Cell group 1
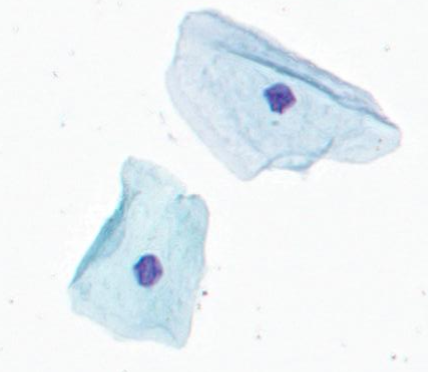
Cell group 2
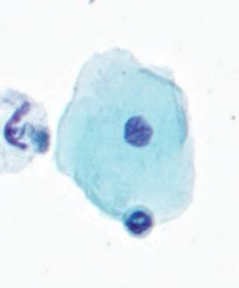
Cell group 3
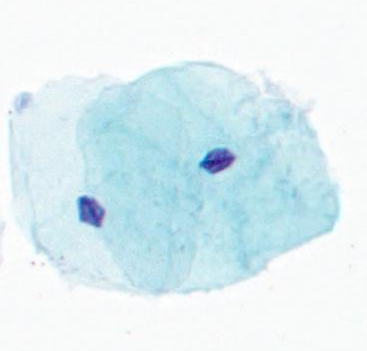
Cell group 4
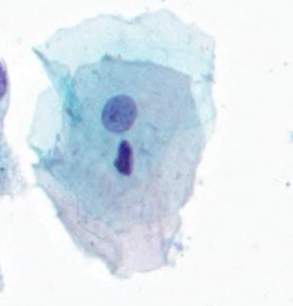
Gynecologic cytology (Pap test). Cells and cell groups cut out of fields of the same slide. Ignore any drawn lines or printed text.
{"cell_group_1": "intermediate squamous cell(s)", "cell_group_2": "intermediate squamous cell(s)", "cell_group_3": "intermediate squamous cell(s)", "cell_group_4": "intermediate squamous cell(s)"}